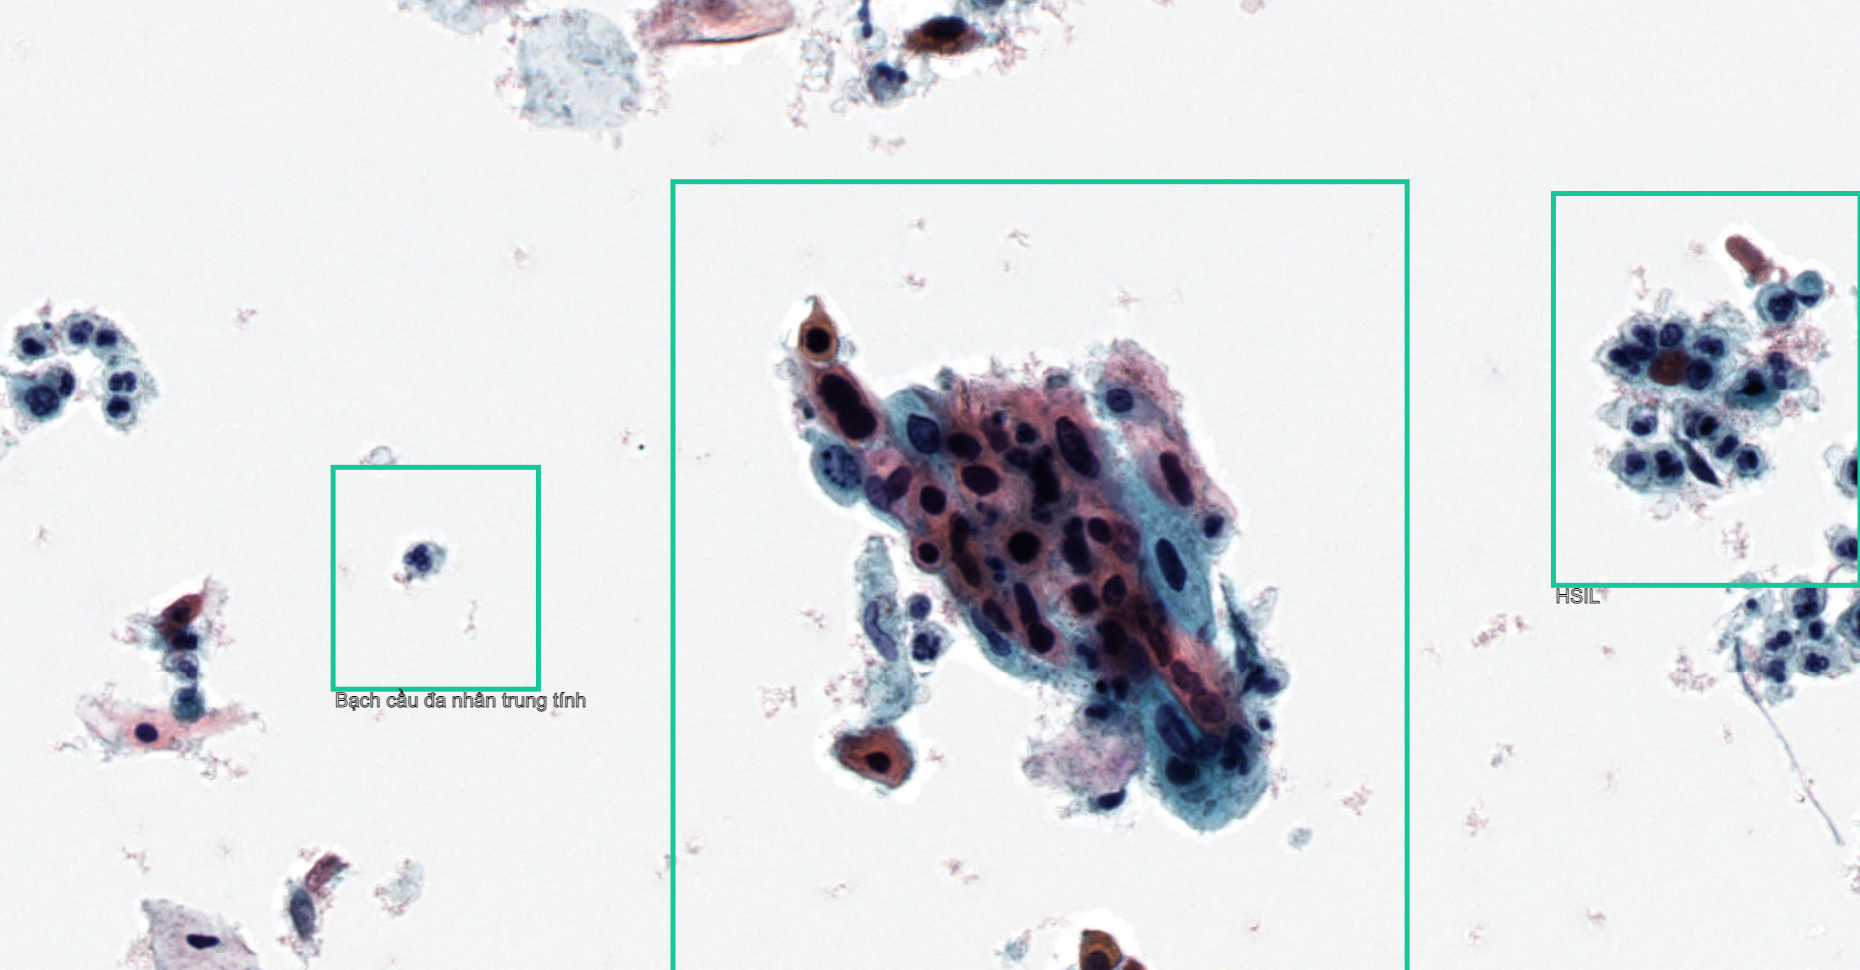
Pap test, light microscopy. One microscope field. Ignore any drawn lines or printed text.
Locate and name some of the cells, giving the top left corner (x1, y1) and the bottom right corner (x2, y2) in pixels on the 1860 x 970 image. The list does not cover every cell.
- x1=333, y1=467, x2=538, y2=689: neutrophil(s)
- x1=673, y1=182, x2=1407, y2=970: squamous cell carcinoma (SCC)